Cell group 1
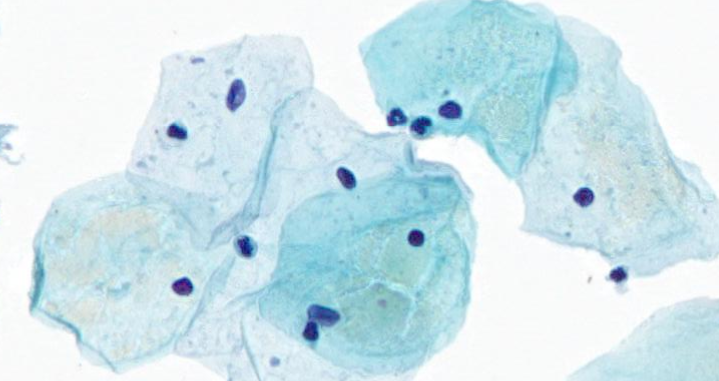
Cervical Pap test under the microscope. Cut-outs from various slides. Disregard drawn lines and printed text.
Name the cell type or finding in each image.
The finding here is superficial squamous cell(s).
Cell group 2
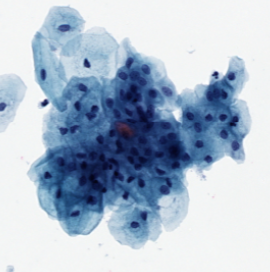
Read as intermediate squamous cell(s).
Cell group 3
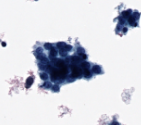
HSIL.
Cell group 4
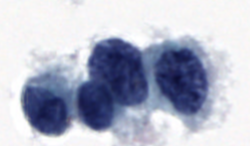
Seen here: HSIL (category: epithelial cell abnormality, squamous).
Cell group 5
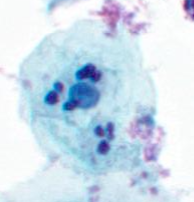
Intermediate squamous cell(s).